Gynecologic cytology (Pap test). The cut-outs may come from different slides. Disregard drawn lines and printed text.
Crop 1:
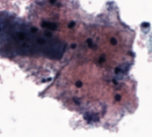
Finding: shift in flora suggestive of bacterial vaginosis
Category: organism
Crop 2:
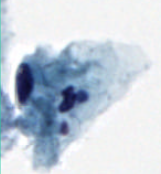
Finding: fungal organisms morphologically consistent with Candida spp.
Category: organism
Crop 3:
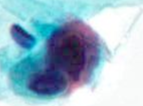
Finding: ASC-H
Category: epithelial cell abnormality, squamous